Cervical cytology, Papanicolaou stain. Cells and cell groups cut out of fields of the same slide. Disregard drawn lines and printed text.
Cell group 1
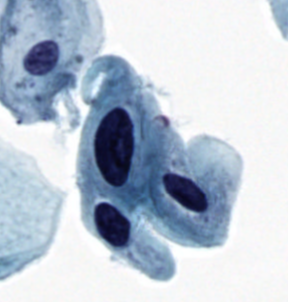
Finding: ASC-H
Category: epithelial cell abnormality, squamous
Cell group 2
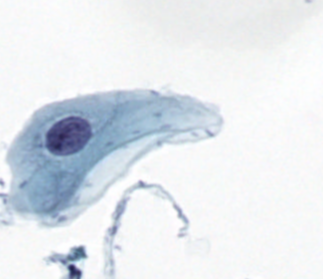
Finding: intermediate squamous cell(s)
Category: normal cellular component
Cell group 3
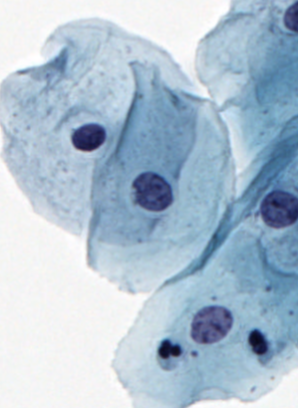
Finding: intermediate squamous cell(s)
Category: normal cellular component
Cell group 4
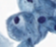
Finding: squamous metaplasia
Category: non-neoplastic finding